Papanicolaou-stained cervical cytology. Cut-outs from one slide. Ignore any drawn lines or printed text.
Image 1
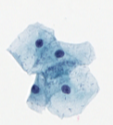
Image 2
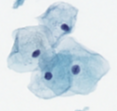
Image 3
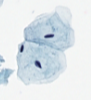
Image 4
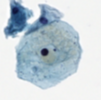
Image 1: intermediate squamous cell(s)
Image 2: superficial squamous cell(s)
Image 3: superficial squamous cell(s)
Image 4: superficial squamous cell(s)